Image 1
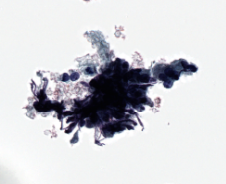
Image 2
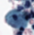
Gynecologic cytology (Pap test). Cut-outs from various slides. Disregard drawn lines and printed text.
Image 1: high-grade squamous intraepithelial lesion (HSIL)
Image 2: parabasal cell(s)